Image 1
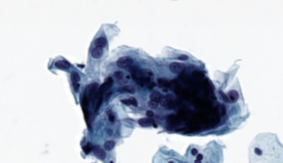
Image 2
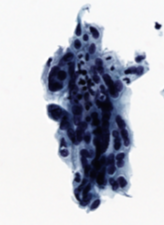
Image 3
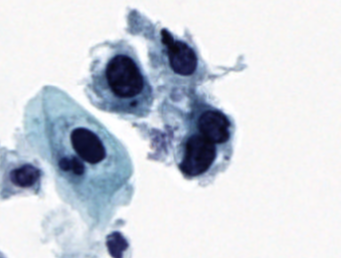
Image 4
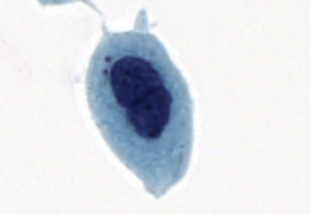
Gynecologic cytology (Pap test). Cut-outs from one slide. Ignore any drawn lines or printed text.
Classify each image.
Image 1: HSIL
Image 2: HSIL
Image 3: ASC-H
Image 4: ASC-H